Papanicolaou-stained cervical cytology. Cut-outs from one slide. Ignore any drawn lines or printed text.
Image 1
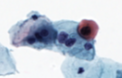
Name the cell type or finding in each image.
Seen here: intermediate squamous cell(s) (category: normal cellular component).
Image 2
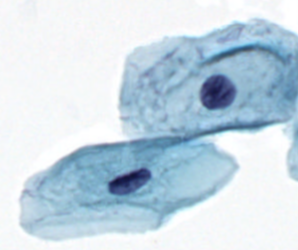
Read as intermediate squamous cell(s).
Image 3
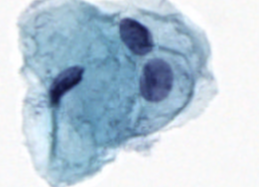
Read as intermediate squamous cell(s).
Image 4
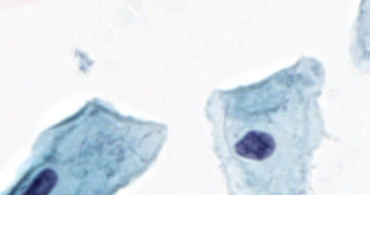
Read as intermediate squamous cell(s).
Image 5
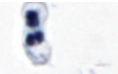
Read as polymorphonuclear neutrophil(s).
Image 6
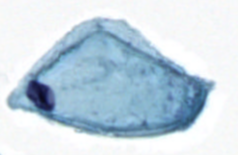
Seen here: intermediate squamous cell(s) (category: normal cellular component).
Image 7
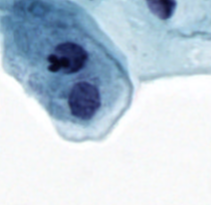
Seen here: intermediate squamous cell(s) (category: normal cellular component).
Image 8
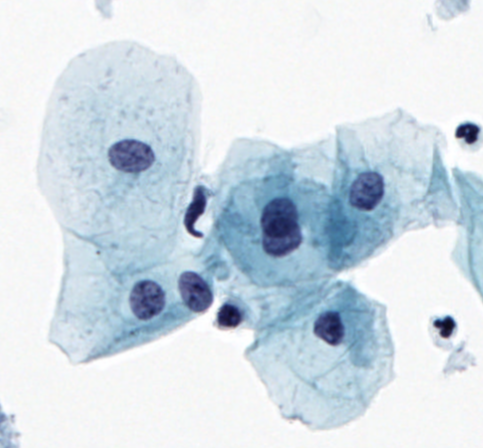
Intermediate squamous cell(s). Category: normal cellular component.